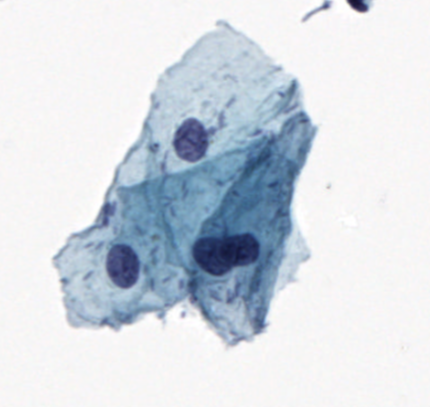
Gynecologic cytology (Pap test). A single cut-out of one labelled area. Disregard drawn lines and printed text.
Intermediate squamous cell(s).